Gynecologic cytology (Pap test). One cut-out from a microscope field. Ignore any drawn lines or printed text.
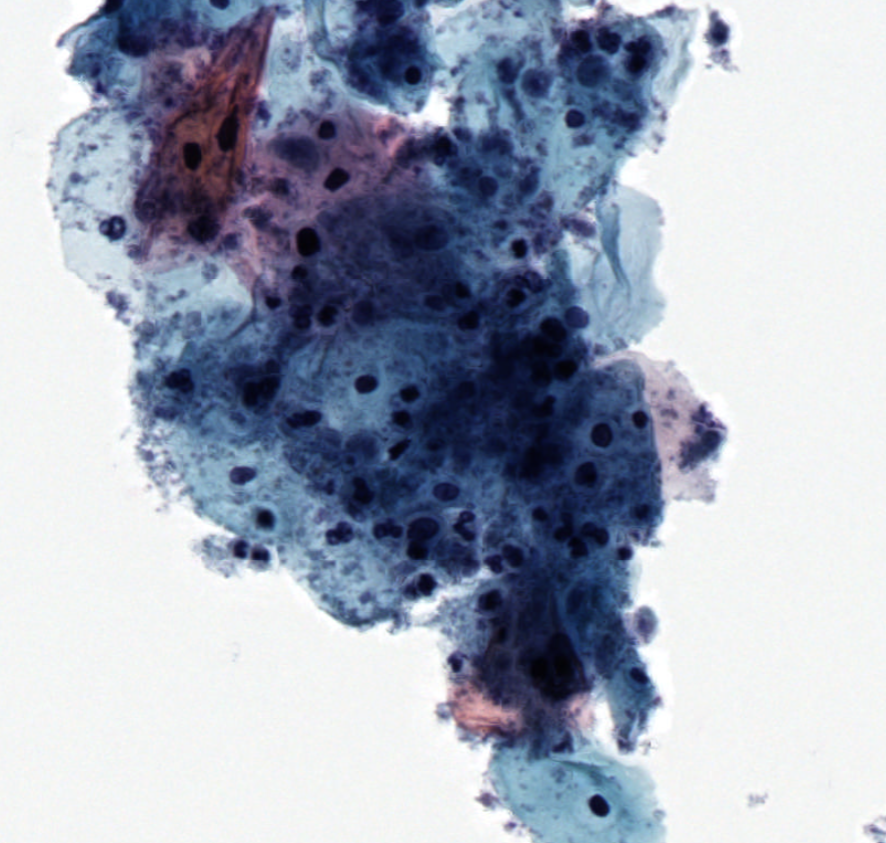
Finding: Gardnerella vaginalis
Category: organism